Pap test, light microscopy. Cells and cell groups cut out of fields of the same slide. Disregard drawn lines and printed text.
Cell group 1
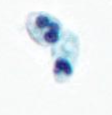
Interpretation: polymorphonuclear neutrophil(s).
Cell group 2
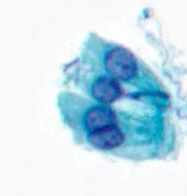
Seen here: endocervical cell(s) (category: normal cellular component).
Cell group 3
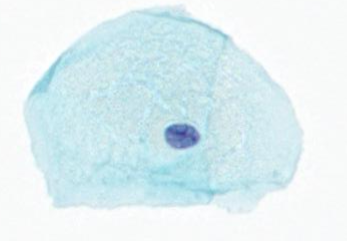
The finding here is intermediate squamous cell(s).
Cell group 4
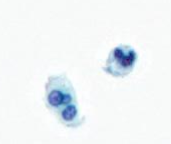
Interpretation: polymorphonuclear neutrophil(s).
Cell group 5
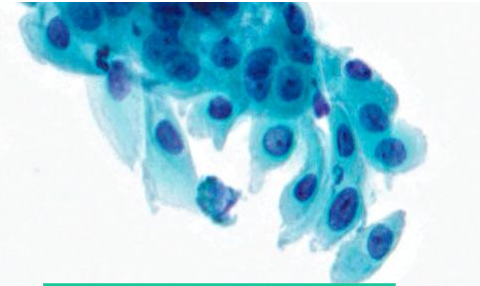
Read as squamous metaplasia.
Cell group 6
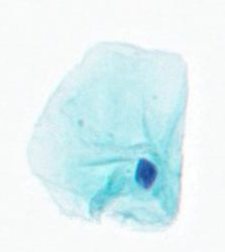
Interpretation: intermediate squamous cell(s).
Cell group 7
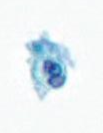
Interpretation: polymorphonuclear neutrophil(s).
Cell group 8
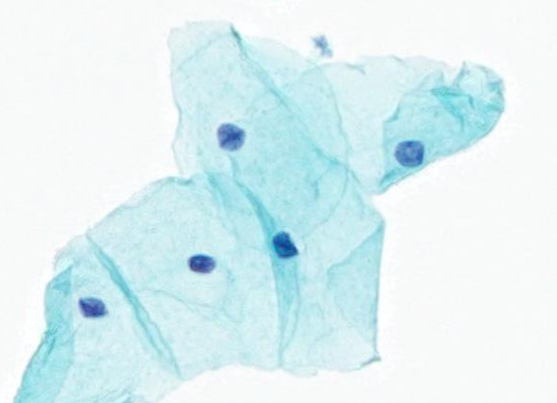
This shows intermediate squamous cell(s).